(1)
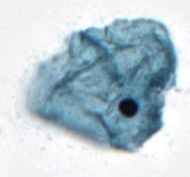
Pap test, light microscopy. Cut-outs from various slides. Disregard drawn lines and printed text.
Interpretation: superficial squamous cell(s).
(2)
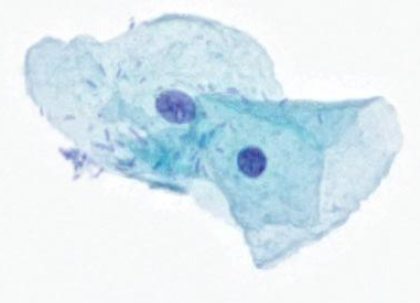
Intermediate squamous cell(s).
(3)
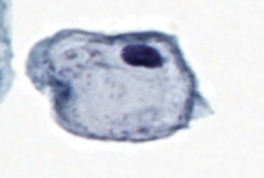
Interpretation: squamous cell(s) with a perinuclear halo.
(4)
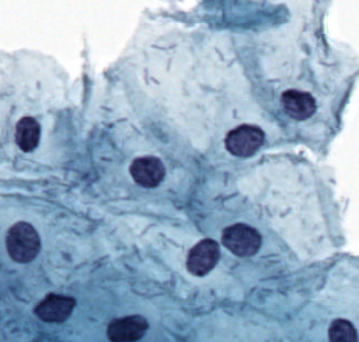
Seen here: intermediate squamous cell(s) (category: normal cellular component).
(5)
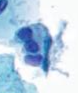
Endocervical cell(s).